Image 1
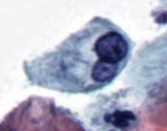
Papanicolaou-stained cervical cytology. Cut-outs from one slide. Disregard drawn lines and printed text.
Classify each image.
This shows atypical squamous cells of undetermined significance (ASC-US).
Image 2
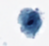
Interpretation: squamous metaplasia.
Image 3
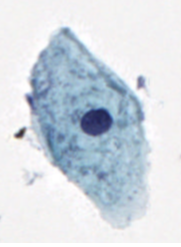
Read as intermediate squamous cell(s).
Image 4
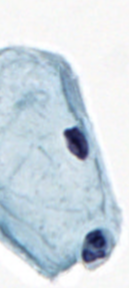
Read as intermediate squamous cell(s).